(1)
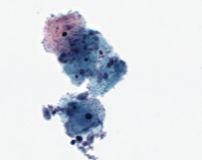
Cervical Pap test under the microscope.
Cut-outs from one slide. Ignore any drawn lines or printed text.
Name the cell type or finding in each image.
The finding here is Gardnerella vaginalis (shift in flora suggestive of bacterial vaginosis).
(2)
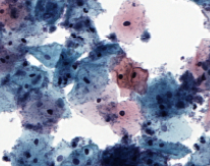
Gardnerella vaginalis (shift in flora suggestive of bacterial vaginosis). Category: organism.